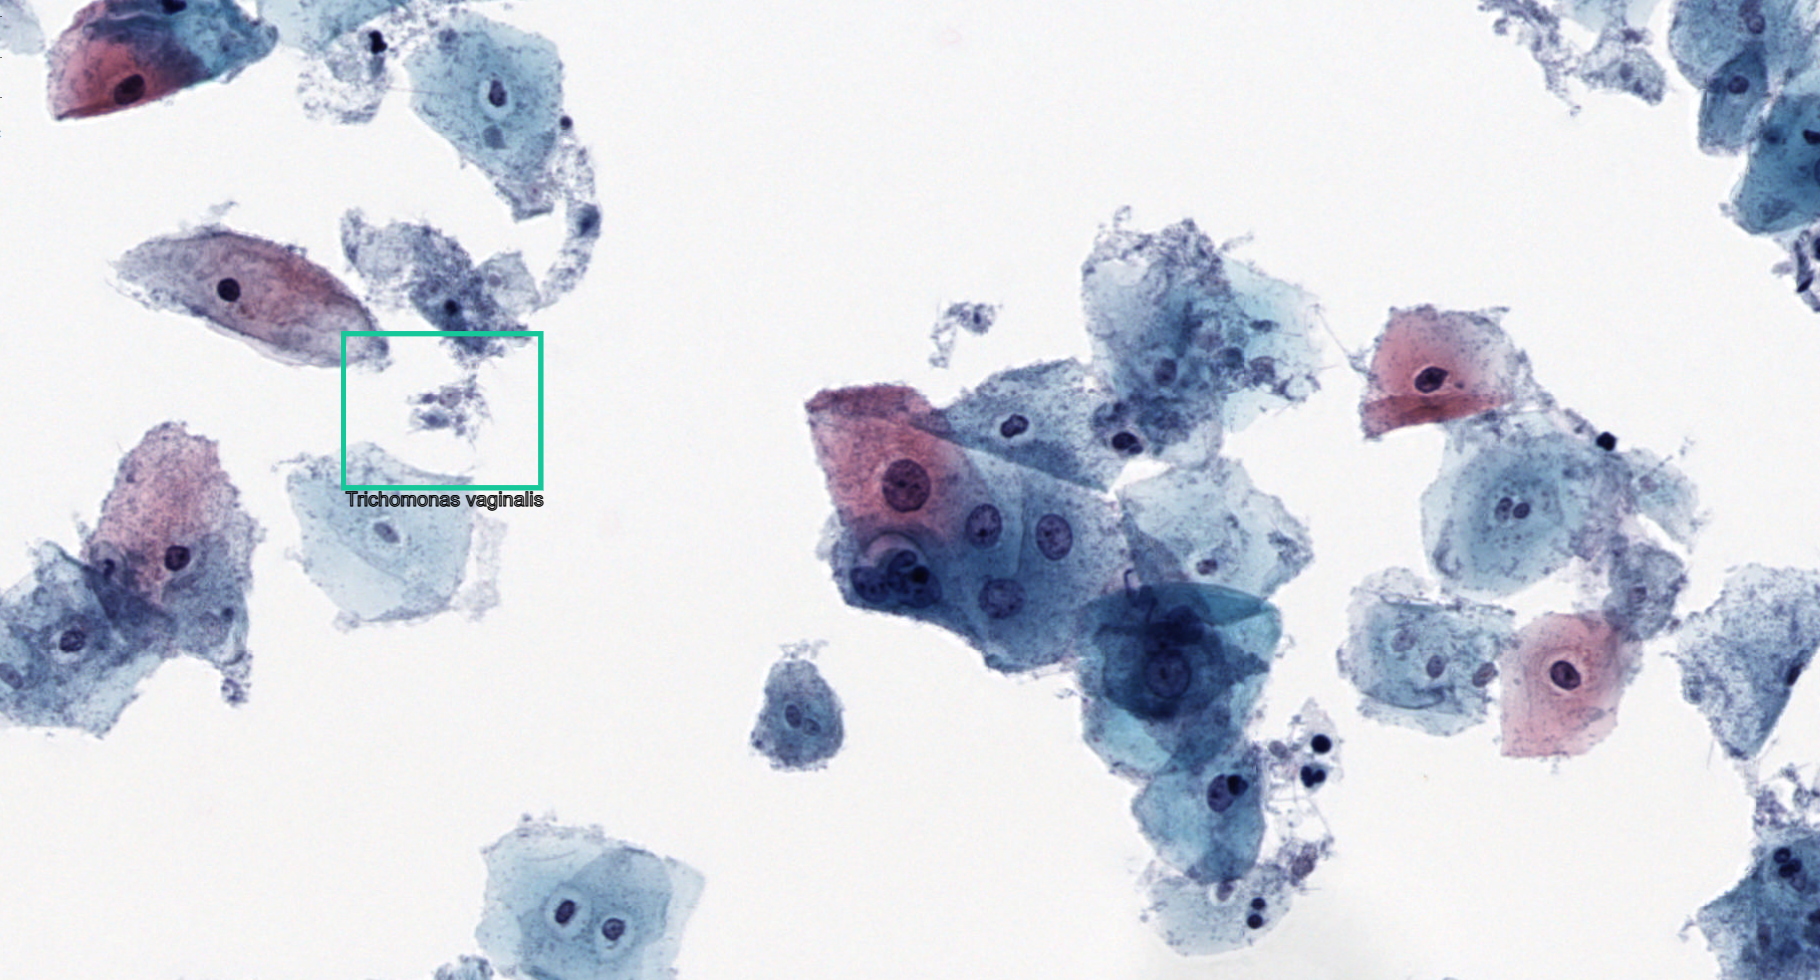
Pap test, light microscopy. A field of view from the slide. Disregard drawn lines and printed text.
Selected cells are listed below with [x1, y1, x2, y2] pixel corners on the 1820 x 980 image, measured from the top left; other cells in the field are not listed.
Trichomonas vaginalis at [344, 334, 541, 488]
Squamous cell(s) with a perinuclear halo at [445, 796, 719, 980]
Trichomonas vaginalis at [466, 142, 612, 242]
Trichomonas vaginalis at [1221, 795, 1393, 941]
Trichomonas vaginalis at [1429, 619, 1550, 732]